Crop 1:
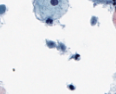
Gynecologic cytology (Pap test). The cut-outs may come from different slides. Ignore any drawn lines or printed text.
This shows Trichomonas vaginalis.
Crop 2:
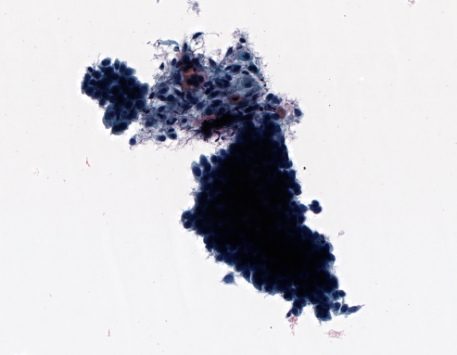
Atypical squamous cells, cannot exclude HSIL (ASC-H). Category: epithelial cell abnormality, squamous.
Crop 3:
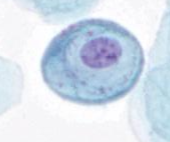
The finding here is squamous metaplasia.
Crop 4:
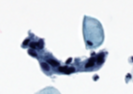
Atypical squamous cells, cannot exclude HSIL (ASC-H).
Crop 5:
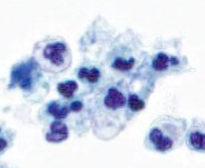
Polymorphonuclear neutrophil(s).
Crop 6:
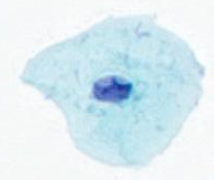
The finding here is intermediate squamous cell(s).
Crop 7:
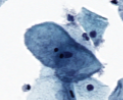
Shift in flora suggestive of bacterial vaginosis.
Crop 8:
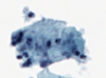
Read as shift in flora suggestive of bacterial vaginosis.